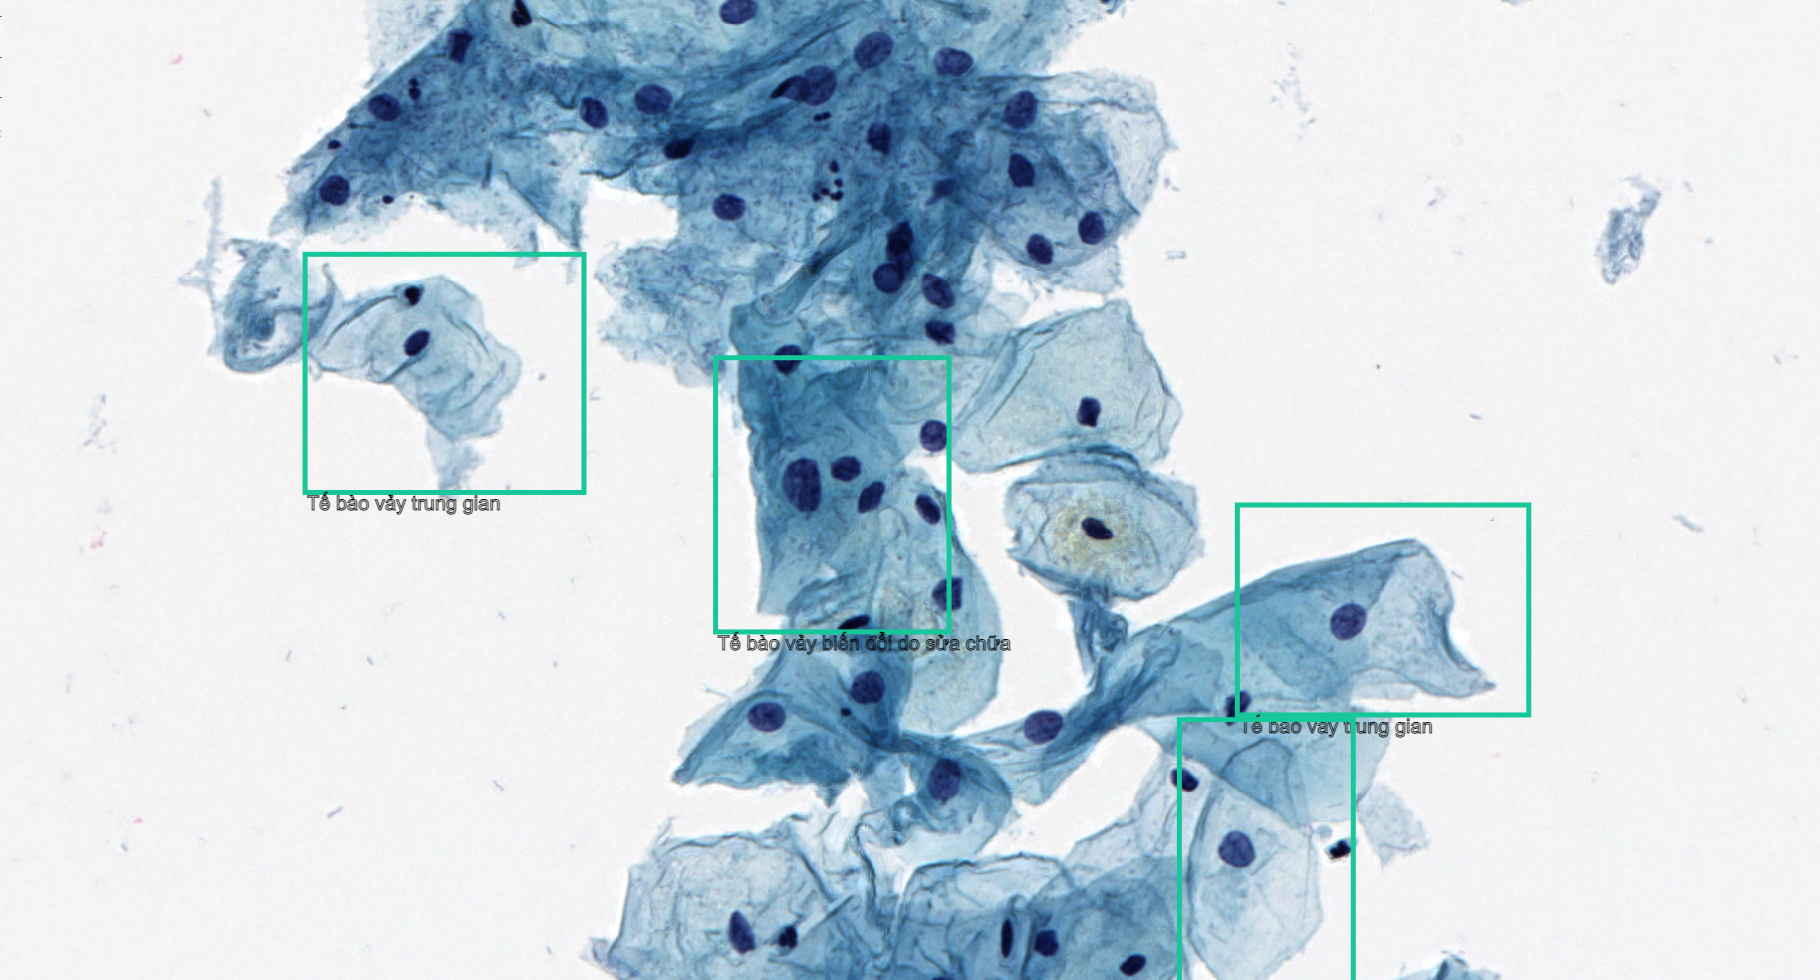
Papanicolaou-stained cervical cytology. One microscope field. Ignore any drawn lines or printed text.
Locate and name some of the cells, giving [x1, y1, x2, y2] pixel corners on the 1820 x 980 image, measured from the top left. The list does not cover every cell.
- [235, 225, 546, 507]: superficial squamous cell(s)
- [305, 254, 584, 492]: intermediate squamous cell(s)
- [631, 599, 905, 811]: intermediate squamous cell(s)
- [716, 358, 949, 632]: squamous cell(s) with repair
- [728, 381, 905, 632]: intermediate squamous cell(s)
- [943, 293, 1222, 485]: intermediate squamous cell(s)
- [1179, 720, 1353, 980]: intermediate squamous cell(s)
- [1237, 505, 1529, 715]: intermediate squamous cell(s)